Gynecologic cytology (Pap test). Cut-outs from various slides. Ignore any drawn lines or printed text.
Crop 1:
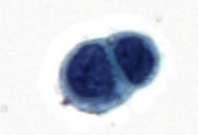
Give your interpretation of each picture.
Interpretation: atypical glandular cells, favor neoplastic (AGC-FN).
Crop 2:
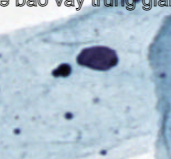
Intermediate squamous cell(s). Category: normal cellular component.
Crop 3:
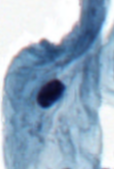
Intermediate squamous cell(s). Category: normal cellular component.
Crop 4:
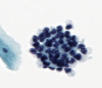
Neutrophil(s).